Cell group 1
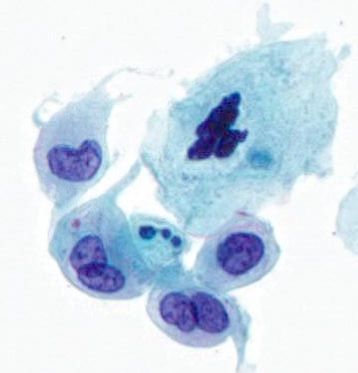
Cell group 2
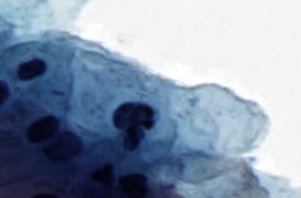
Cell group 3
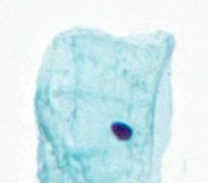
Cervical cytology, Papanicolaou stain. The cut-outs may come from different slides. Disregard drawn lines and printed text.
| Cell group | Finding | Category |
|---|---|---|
| 1 | HSIL | epithelial cell abnormality, squamous |
| 2 | intermediate squamous cell(s) | normal cellular component |
| 3 | superficial squamous cell(s) | normal cellular component |